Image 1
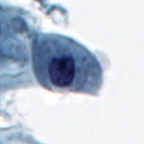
Cervical cytology, Papanicolaou stain.
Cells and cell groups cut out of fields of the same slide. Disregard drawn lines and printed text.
Finding: squamous metaplasia
Category: non-neoplastic finding
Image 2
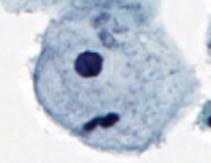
Finding: superficial squamous cell(s)
Category: normal cellular component
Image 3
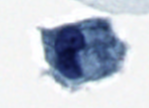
Finding: endocervical cell(s)
Category: normal cellular component
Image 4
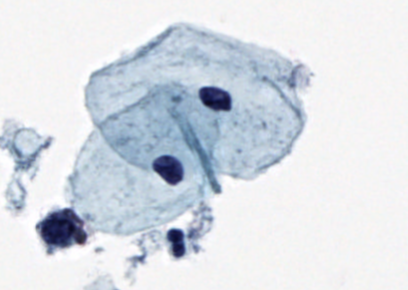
Finding: superficial squamous cell(s)
Category: normal cellular component
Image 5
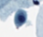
Finding: parabasal cell(s)
Category: normal cellular component
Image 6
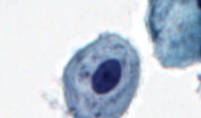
Finding: parabasal cell(s)
Category: normal cellular component